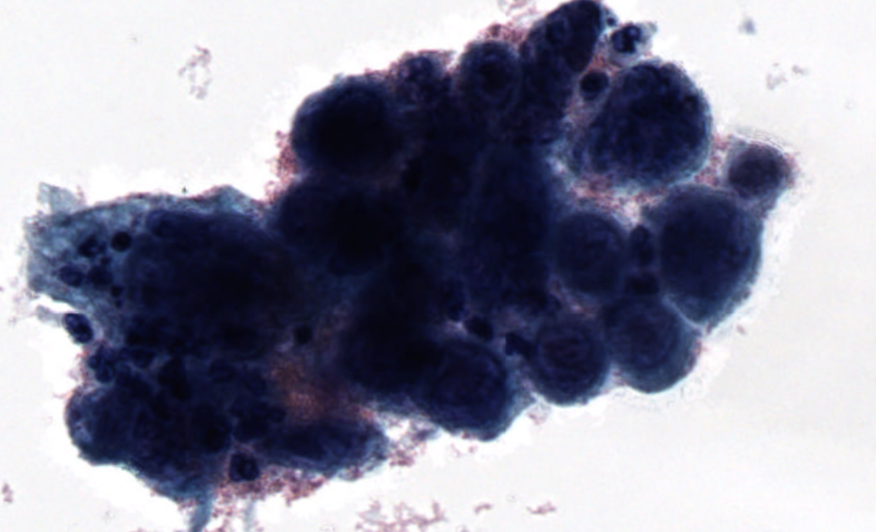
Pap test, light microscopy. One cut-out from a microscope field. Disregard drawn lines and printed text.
Interpretation: HSV-infected cell(s).